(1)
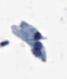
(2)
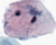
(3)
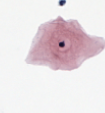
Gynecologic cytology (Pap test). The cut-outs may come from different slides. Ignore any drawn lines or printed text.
Image 1: endocervical cell(s)
Image 2: superficial squamous cell(s)
Image 3: superficial squamous cell(s)